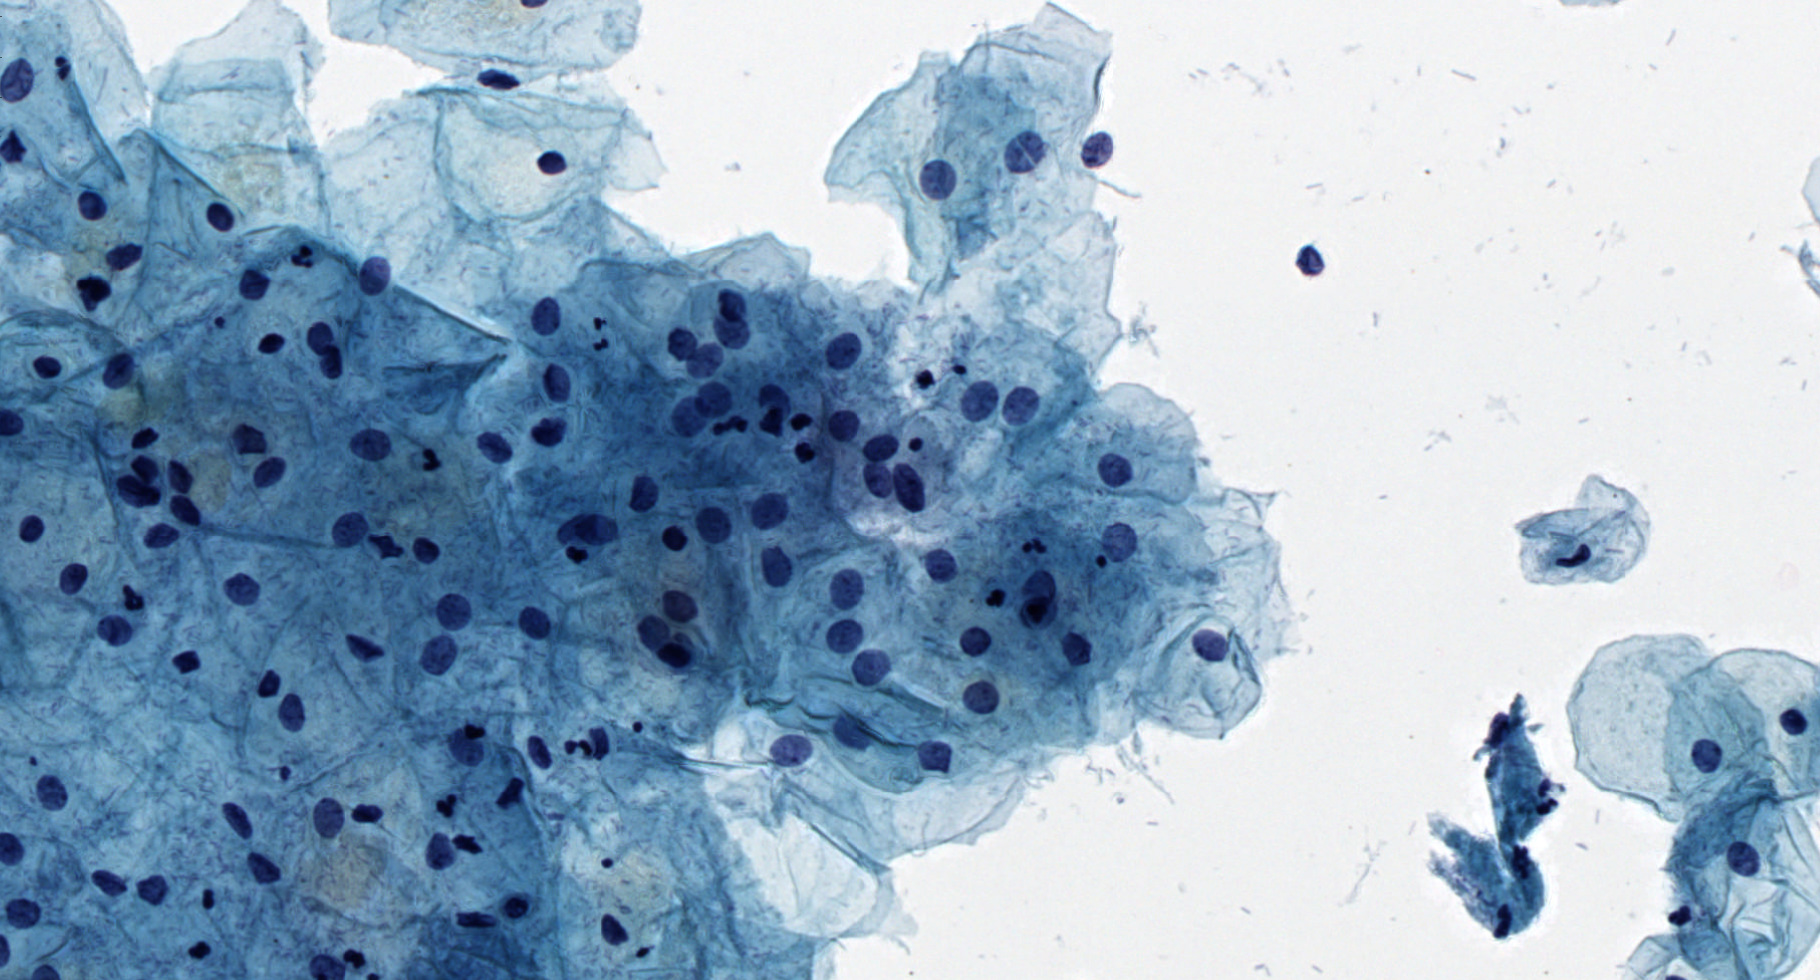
Cervical Pap test under the microscope.
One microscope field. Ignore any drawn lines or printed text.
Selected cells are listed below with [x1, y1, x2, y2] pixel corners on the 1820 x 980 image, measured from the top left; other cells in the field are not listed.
1. Intermediate squamous cell(s): [752, 347, 1309, 903]
2. Intermediate squamous cell(s): [764, 0, 1145, 290]
3. Lymphocyte(s): [1253, 214, 1361, 301]
4. Lymphocyte(s): [1280, 229, 1347, 289]
5. Intermediate squamous cell(s): [1475, 472, 1717, 594]
6. Squamous cell(s) with repair: [1499, 450, 1671, 612]
7. Intermediate squamous cell(s): [1552, 613, 1820, 980]